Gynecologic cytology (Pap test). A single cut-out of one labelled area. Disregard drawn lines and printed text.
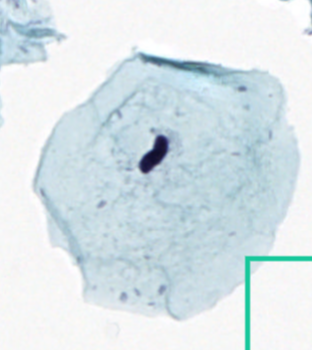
Superficial squamous cell(s). Category: normal cellular component.